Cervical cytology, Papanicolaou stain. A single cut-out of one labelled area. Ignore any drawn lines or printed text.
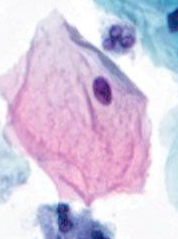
Interpretation: superficial squamous cell(s).